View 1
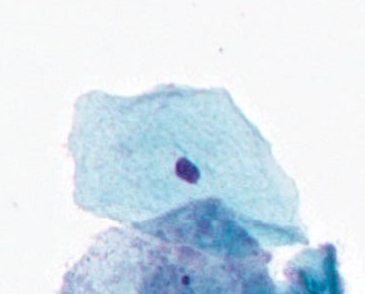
Papanicolaou-stained cervical cytology.
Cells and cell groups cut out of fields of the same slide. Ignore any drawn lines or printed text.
{"finding": "superficial squamous cell(s)", "category": "normal cellular component"}
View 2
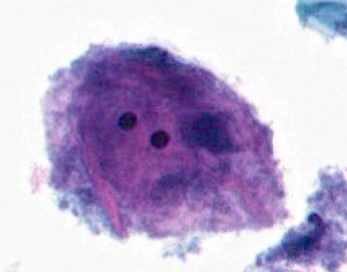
{"finding": "Gardnerella vaginalis", "category": "organism"}
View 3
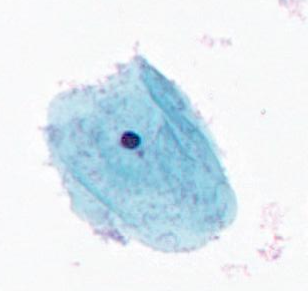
{"finding": "superficial squamous cell(s)", "category": "normal cellular component"}
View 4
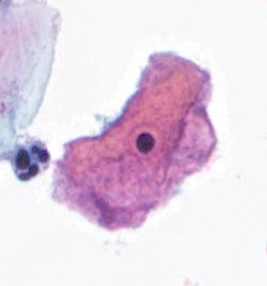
{"finding": "superficial squamous cell(s)", "category": "normal cellular component"}